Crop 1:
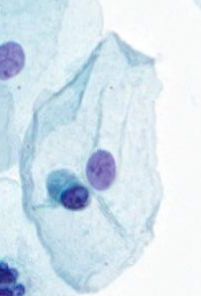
Gynecologic cytology (Pap test).
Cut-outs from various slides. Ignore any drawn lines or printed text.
Finding: intermediate squamous cell(s)
Category: normal cellular component
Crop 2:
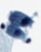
Finding: endocervical cell(s)
Category: normal cellular component